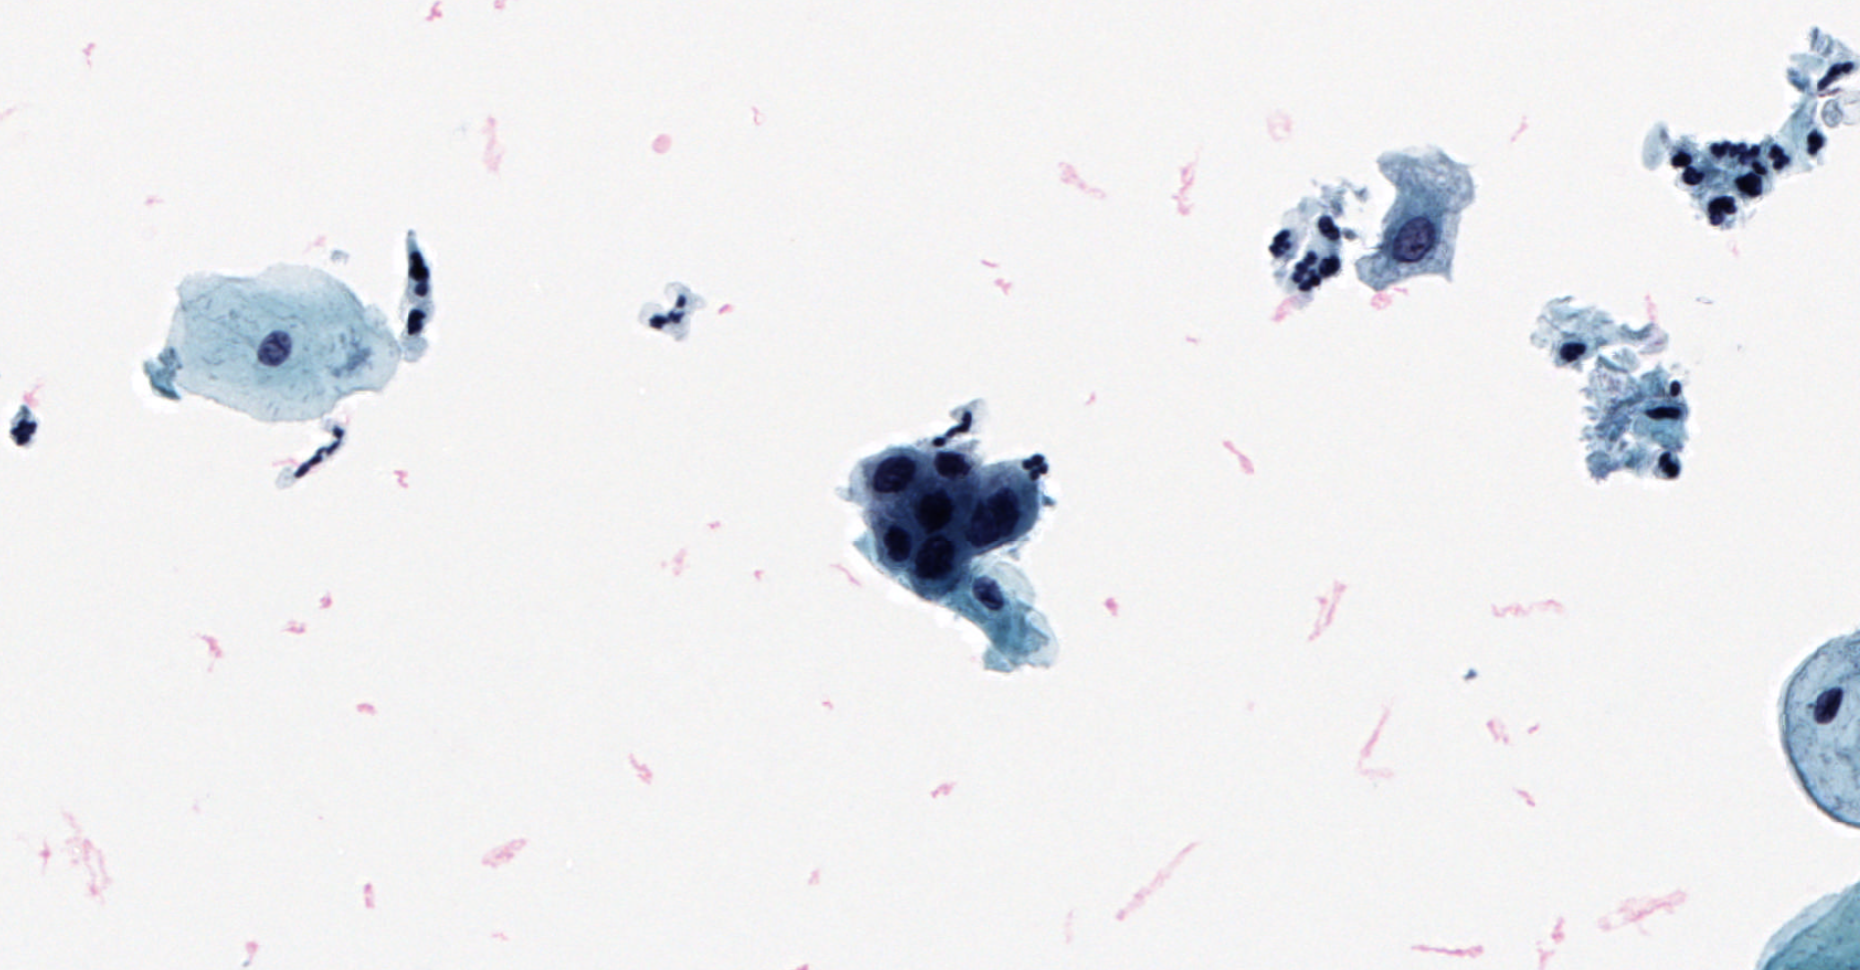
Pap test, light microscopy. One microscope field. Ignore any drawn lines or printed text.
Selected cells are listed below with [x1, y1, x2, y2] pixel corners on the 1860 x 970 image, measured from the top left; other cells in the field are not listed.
1. Intermediate squamous cell(s): [89, 235, 568, 545]
2. High-grade squamous intraepithelial lesion (HSIL): [725, 366, 1143, 716]
3. Squamous cell(s) with repair: [1272, 121, 1587, 335]